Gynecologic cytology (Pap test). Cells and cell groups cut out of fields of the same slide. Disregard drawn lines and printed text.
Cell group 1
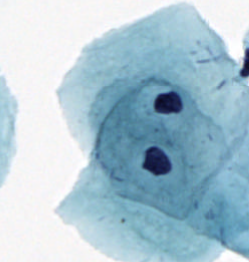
This shows superficial squamous cell(s).
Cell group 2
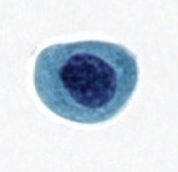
The finding here is parabasal cell(s).
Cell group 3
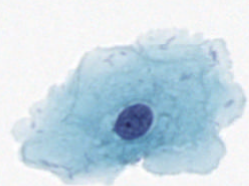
Seen here: intermediate squamous cell(s) (category: normal cellular component).
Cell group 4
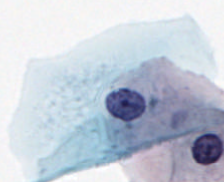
Read as intermediate squamous cell(s).
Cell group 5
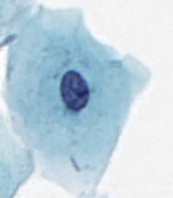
Seen here: intermediate squamous cell(s) (category: normal cellular component).